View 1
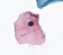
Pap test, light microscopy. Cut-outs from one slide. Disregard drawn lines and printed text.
The finding here is superficial squamous cell(s).
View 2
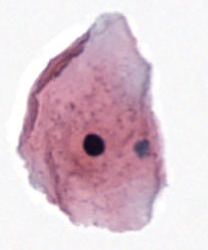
Read as superficial squamous cell(s).
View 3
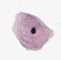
Superficial squamous cell(s).
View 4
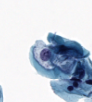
This shows LSIL.
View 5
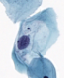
LSIL. Category: epithelial cell abnormality, squamous.